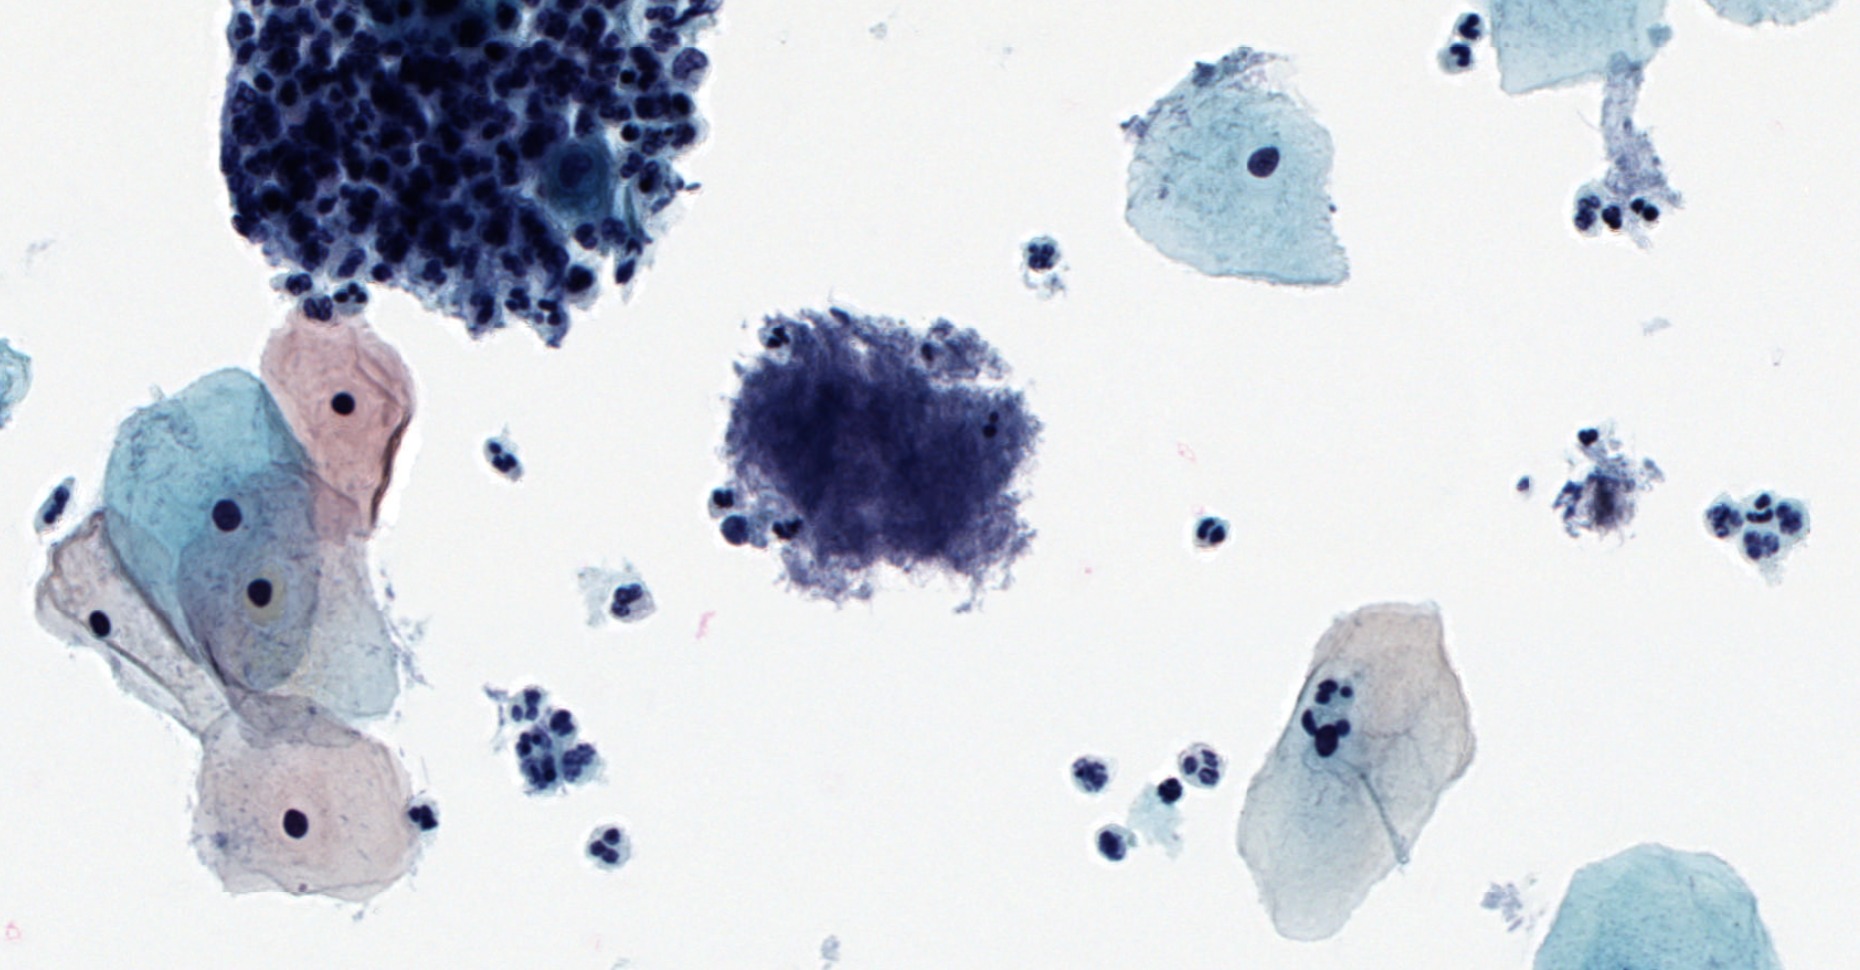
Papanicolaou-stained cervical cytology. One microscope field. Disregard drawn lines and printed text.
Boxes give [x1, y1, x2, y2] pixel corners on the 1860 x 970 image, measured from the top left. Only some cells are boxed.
1. Superficial squamous cell(s): [148, 674, 516, 947]
2. Superficial squamous cell(s): [232, 302, 448, 547]
3. Bacteria morphologically consistent with Actinomyces spp.: [712, 289, 1036, 617]
4. Intermediate squamous cell(s): [1093, 47, 1488, 327]
5. Superficial squamous cell(s): [1174, 565, 1495, 924]